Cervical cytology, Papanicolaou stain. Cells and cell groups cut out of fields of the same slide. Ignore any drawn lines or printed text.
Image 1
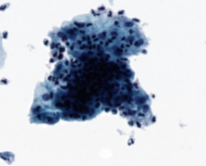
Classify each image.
This shows neutrophil(s).
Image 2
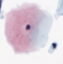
Superficial squamous cell(s).
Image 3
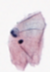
This shows superficial squamous cell(s).
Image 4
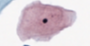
Superficial squamous cell(s). Category: normal cellular component.
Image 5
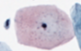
Interpretation: superficial squamous cell(s).